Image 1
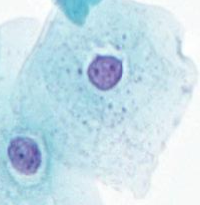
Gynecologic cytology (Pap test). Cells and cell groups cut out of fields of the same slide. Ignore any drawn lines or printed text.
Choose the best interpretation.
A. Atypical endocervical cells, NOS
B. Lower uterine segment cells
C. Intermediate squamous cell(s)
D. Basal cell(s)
C. Intermediate squamous cell(s)
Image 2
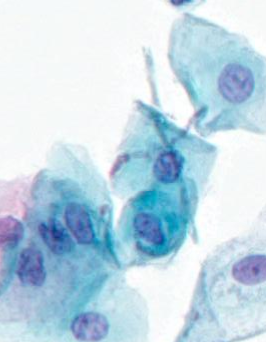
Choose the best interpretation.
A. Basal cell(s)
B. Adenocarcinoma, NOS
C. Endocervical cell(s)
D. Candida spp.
D. Candida spp.